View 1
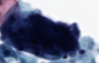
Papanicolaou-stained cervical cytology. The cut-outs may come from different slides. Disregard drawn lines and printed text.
Finding: Gardnerella vaginalis (shift in flora suggestive of bacterial vaginosis)
Category: organism
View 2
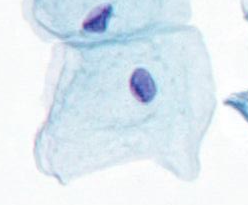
Finding: intermediate squamous cell(s)
Category: normal cellular component
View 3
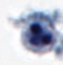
Finding: neutrophil(s)